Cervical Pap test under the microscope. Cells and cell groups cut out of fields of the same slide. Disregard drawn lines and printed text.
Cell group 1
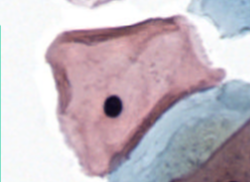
Superficial squamous cell(s).
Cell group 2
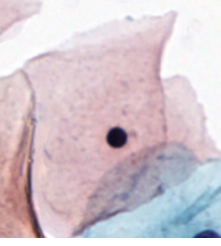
Interpretation: superficial squamous cell(s).
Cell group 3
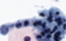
The finding here is neutrophil(s).